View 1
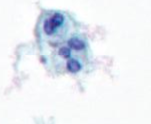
Papanicolaou-stained cervical cytology.
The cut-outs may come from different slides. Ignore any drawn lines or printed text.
Neutrophil(s).
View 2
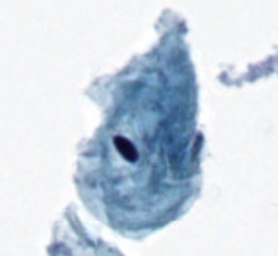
This shows Gardnerella vaginalis.
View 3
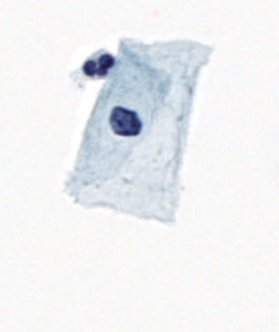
Seen here: intermediate squamous cell(s) (category: normal cellular component).
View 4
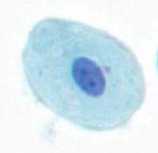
Intermediate squamous cell(s). Category: normal cellular component.